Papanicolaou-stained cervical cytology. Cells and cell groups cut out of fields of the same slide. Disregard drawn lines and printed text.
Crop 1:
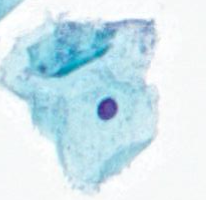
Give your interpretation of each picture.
Seen here: intermediate squamous cell(s) (category: normal cellular component).
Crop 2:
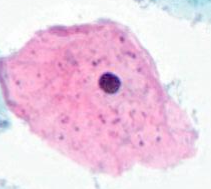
Superficial squamous cell(s). Category: normal cellular component.
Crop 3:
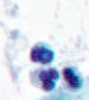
Interpretation: neutrophil(s).
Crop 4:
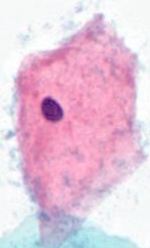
This shows superficial squamous cell(s).
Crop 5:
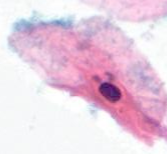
Interpretation: superficial squamous cell(s).
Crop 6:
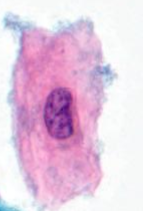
Interpretation: atypical squamous cells of undetermined significance (ASC-US).
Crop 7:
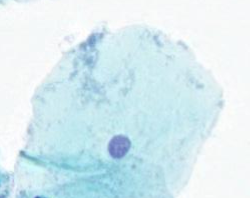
Intermediate squamous cell(s). Category: normal cellular component.
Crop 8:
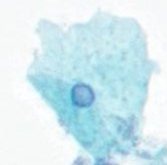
Interpretation: intermediate squamous cell(s).